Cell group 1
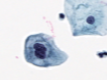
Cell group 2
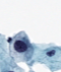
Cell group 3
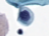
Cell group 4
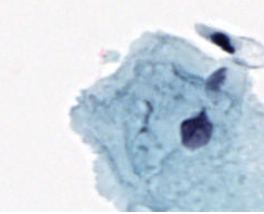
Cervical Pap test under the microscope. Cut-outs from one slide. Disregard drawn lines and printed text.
{"cell_group_1": "ASC-US", "cell_group_2": "ASC-US", "cell_group_3": "ASC-US", "cell_group_4": "intermediate squamous cell(s)"}